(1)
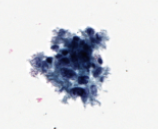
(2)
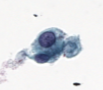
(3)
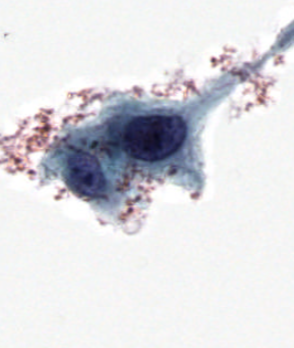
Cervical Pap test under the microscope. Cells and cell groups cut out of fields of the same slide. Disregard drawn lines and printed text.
Image 1: ASC-H
Image 2: HSIL
Image 3: HSIL